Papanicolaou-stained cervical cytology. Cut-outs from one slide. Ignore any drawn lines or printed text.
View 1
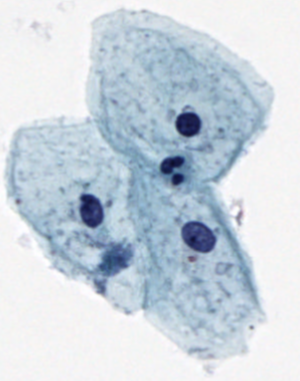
{"finding": "superficial squamous cell(s)", "category": "normal cellular component"}
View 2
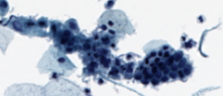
{"finding": "parabasal cell(s)", "category": "normal cellular component"}
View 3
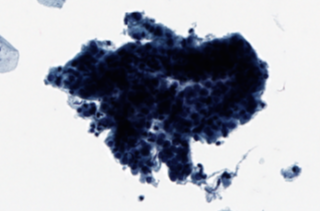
{"finding": "parabasal cell(s)", "category": "normal cellular component"}
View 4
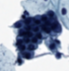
{"finding": "parabasal cell(s)", "category": "normal cellular component"}
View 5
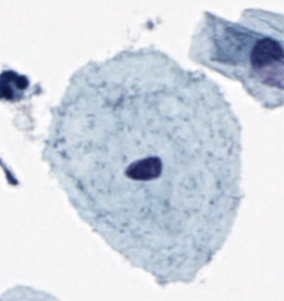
{"finding": "superficial squamous cell(s)", "category": "normal cellular component"}
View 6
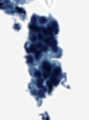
{"finding": "parabasal cell(s)", "category": "normal cellular component"}
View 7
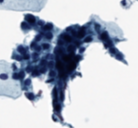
{"finding": "parabasal cell(s)", "category": "normal cellular component"}
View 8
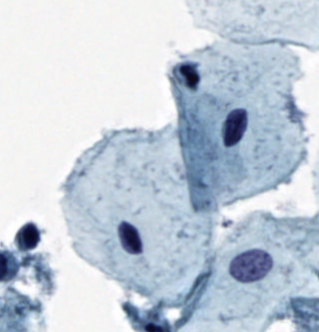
{"finding": "superficial squamous cell(s)", "category": "normal cellular component"}